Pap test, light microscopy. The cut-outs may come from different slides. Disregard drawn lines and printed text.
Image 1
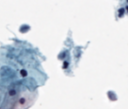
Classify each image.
The finding here is Trichomonas vaginalis.
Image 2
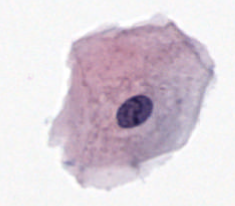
Intermediate squamous cell(s).
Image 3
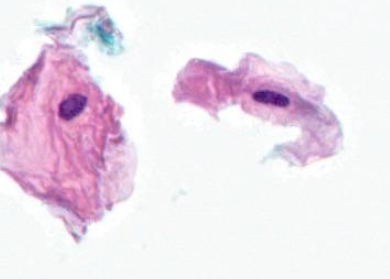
Interpretation: superficial squamous cell(s).
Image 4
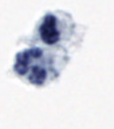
This shows polymorphonuclear neutrophil(s).
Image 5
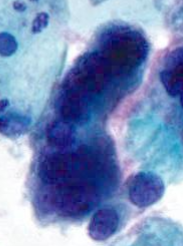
Endocervical cell(s). Category: normal cellular component.